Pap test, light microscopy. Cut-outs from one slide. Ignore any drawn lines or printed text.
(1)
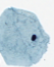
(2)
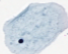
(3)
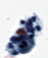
{"image_1": "superficial squamous cell(s)", "image_2": "superficial squamous cell(s)", "image_3": "neutrophil(s)"}